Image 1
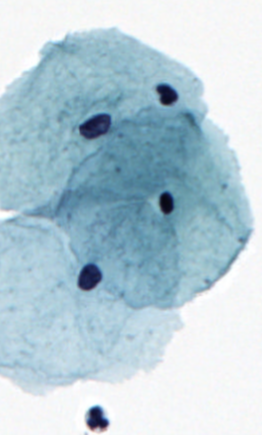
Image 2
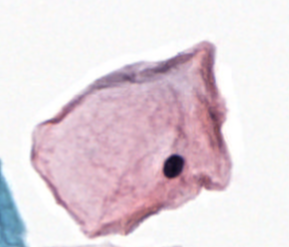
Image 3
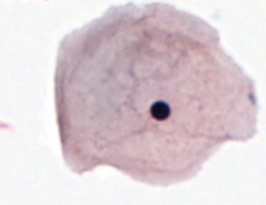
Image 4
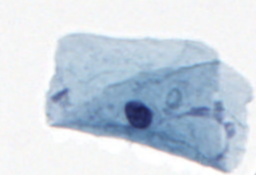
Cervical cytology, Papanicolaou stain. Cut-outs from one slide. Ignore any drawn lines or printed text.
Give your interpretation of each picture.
Image 1: superficial squamous cell(s)
Image 2: superficial squamous cell(s)
Image 3: superficial squamous cell(s)
Image 4: intermediate squamous cell(s)